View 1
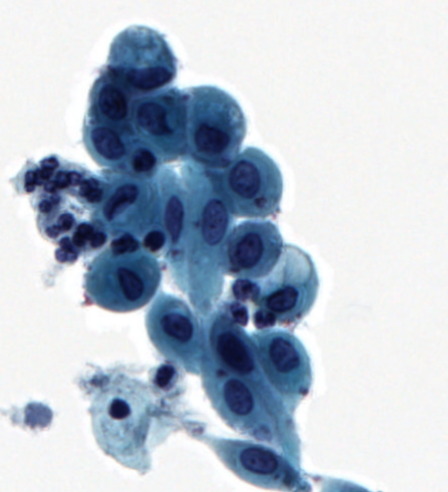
Pap test, light microscopy.
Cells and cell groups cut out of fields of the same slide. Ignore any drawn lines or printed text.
ASC-H.
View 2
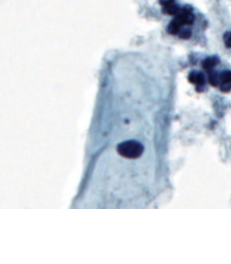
Interpretation: intermediate squamous cell(s).